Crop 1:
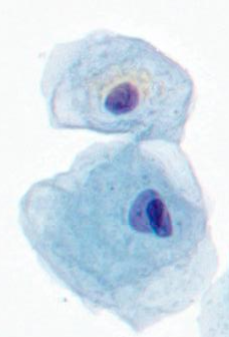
Papanicolaou-stained cervical cytology.
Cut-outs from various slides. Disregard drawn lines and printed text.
Seen here: intermediate squamous cell(s) (category: normal cellular component).
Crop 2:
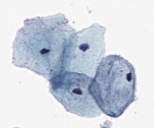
Interpretation: intermediate squamous cell(s).
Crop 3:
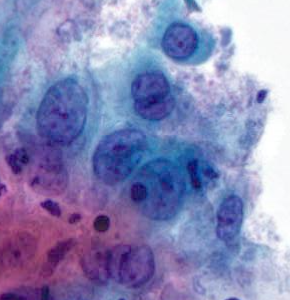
Endocervical cells with repair.
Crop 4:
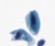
This shows squamous metaplasia.